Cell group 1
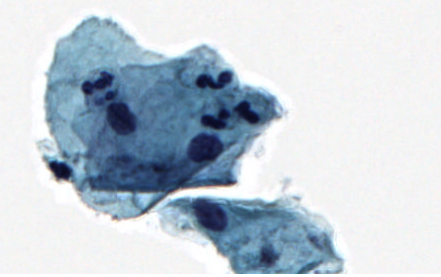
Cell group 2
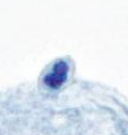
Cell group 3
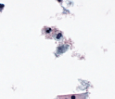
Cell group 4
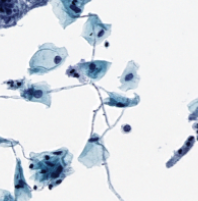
Pap test, light microscopy.
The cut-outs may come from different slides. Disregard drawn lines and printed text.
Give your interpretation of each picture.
Cell group 1: intermediate squamous cell(s)
Cell group 2: polymorphonuclear neutrophil(s)
Cell group 3: Trichomonas vaginalis
Cell group 4: Candida spp.